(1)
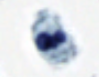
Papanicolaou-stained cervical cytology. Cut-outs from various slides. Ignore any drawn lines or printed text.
Finding: neutrophil(s)
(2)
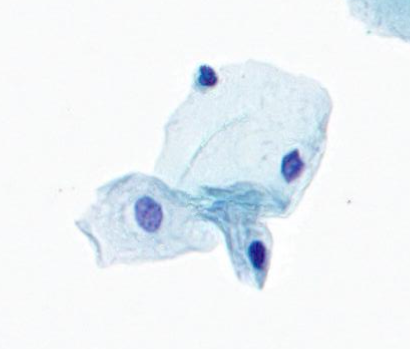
Finding: intermediate squamous cell(s)
Category: normal cellular component